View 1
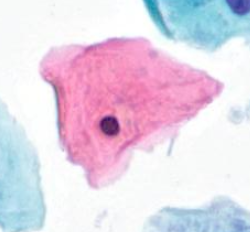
Pap test, light microscopy.
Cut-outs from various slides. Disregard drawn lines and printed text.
Superficial squamous cell(s).
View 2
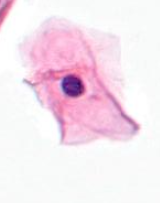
Seen here: superficial squamous cell(s) (category: normal cellular component).
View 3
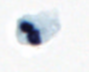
Read as neutrophil(s).
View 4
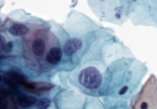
LSIL. Category: epithelial cell abnormality, squamous.
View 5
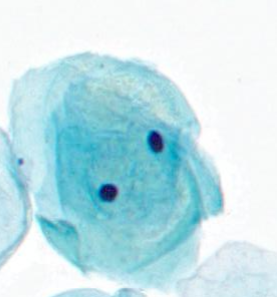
Superficial squamous cell(s). Category: normal cellular component.
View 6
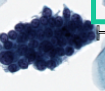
Read as endocervical glandular cell(s).
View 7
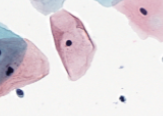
Read as superficial squamous cell(s).
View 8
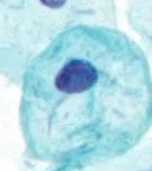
Read as atypical squamous cells of undetermined significance (ASC-US).